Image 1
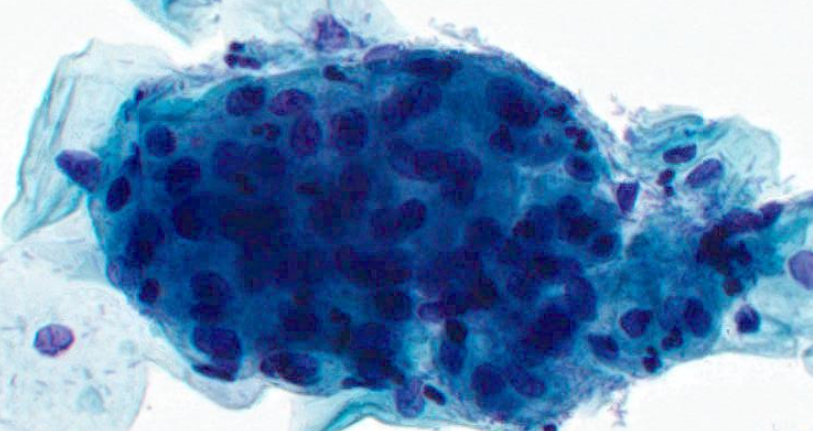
Pap test, light microscopy.
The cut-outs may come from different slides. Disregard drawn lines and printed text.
Finding: squamous metaplasia
Category: non-neoplastic finding
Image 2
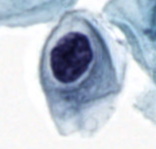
Finding: low-grade squamous intraepithelial lesion (LSIL)
Category: epithelial cell abnormality, squamous
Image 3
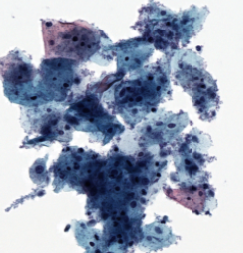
Finding: Gardnerella vaginalis (shift in flora suggestive of bacterial vaginosis)
Category: organism
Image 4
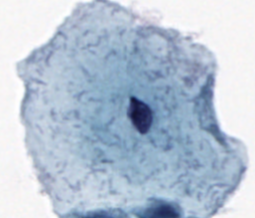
Finding: superficial squamous cell(s)
Category: normal cellular component
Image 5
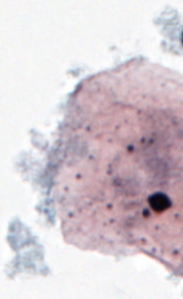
Finding: superficial squamous cell(s)
Category: normal cellular component
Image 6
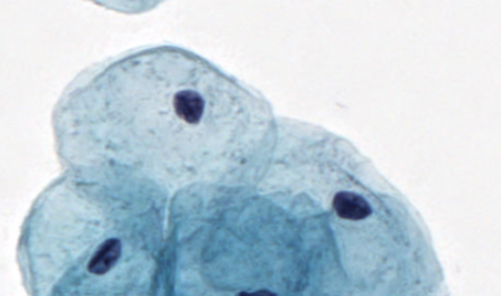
Finding: intermediate squamous cell(s)
Category: normal cellular component
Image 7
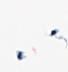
Finding: polymorphonuclear neutrophil(s)
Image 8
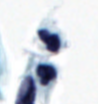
Finding: polymorphonuclear neutrophil(s)